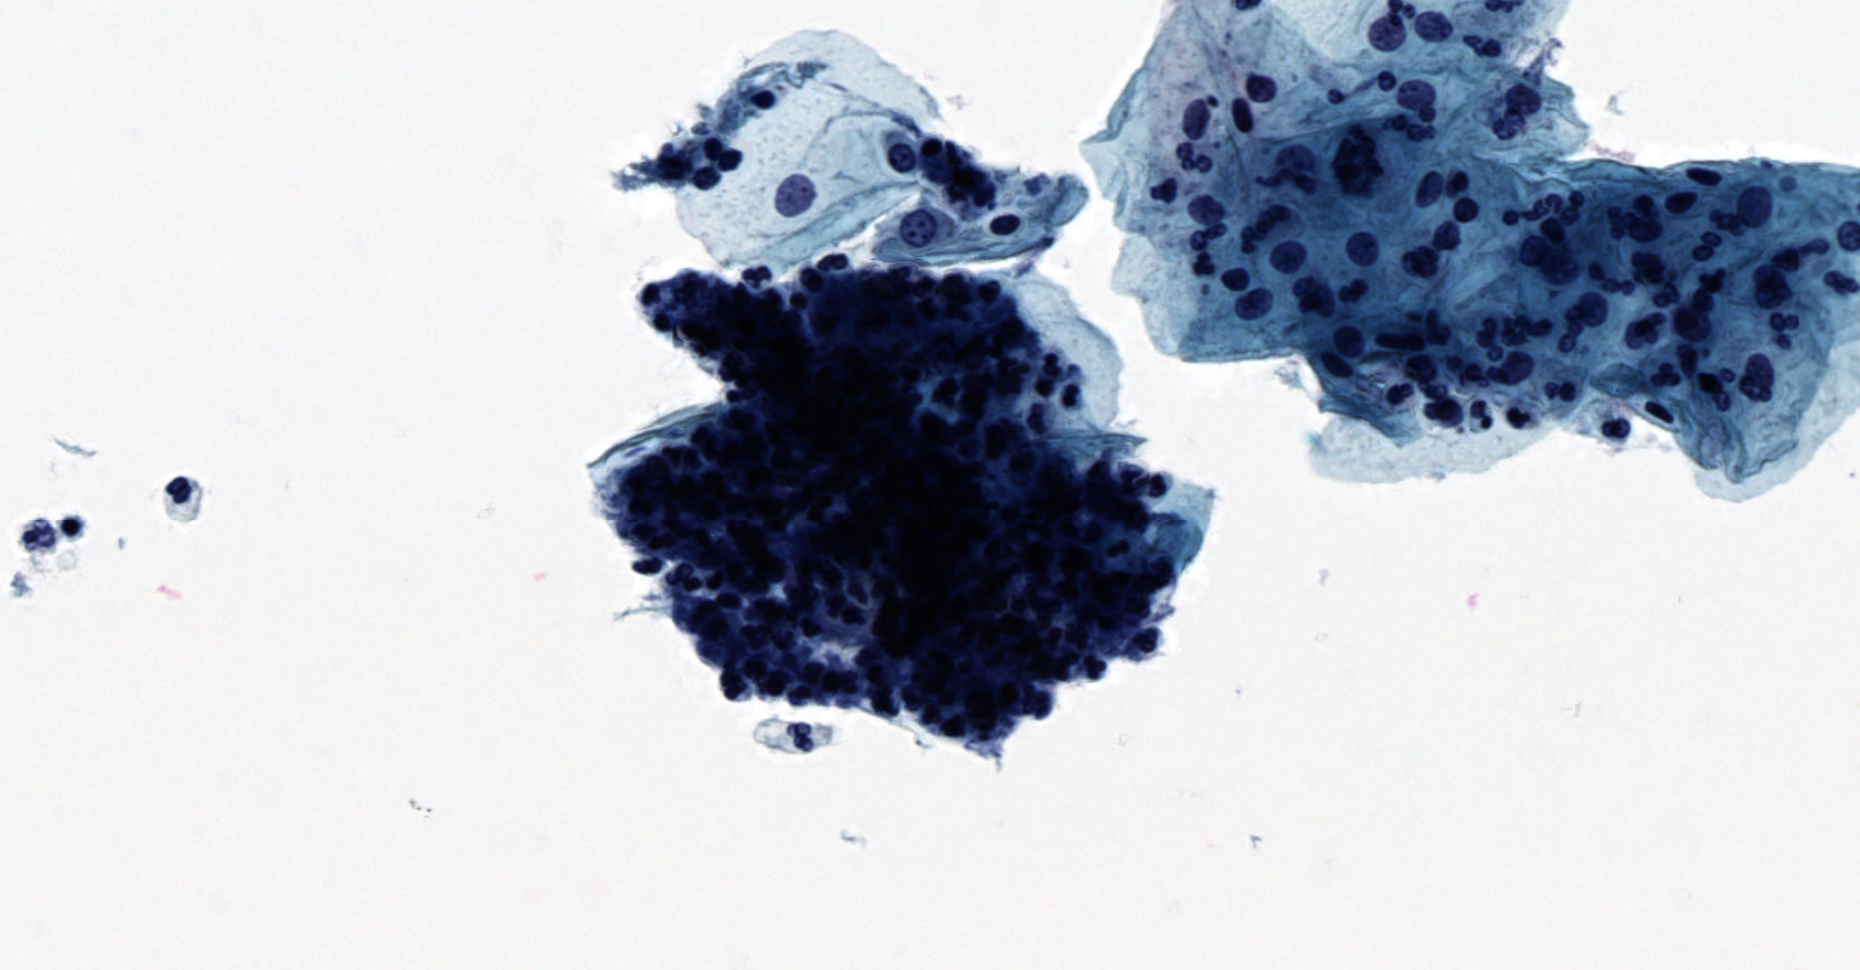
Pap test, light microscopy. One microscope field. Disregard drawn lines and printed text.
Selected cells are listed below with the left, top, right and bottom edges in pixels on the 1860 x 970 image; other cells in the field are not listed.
Polymorphonuclear neutrophil(s) at left=17, top=477, right=109, bottom=584
Polymorphonuclear neutrophil(s) at left=144, top=449, right=232, bottom=573